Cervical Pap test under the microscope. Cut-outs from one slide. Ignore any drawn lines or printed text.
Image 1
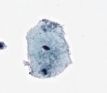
Finding: shift in flora suggestive of bacterial vaginosis
Category: organism
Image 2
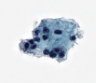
Finding: shift in flora suggestive of bacterial vaginosis
Category: organism
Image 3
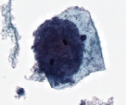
Finding: shift in flora suggestive of bacterial vaginosis
Category: organism